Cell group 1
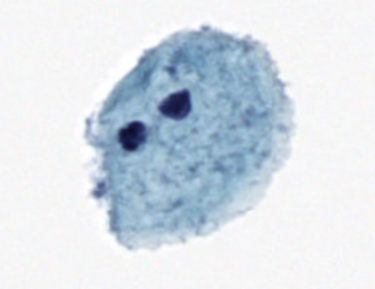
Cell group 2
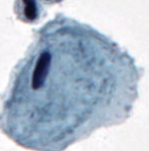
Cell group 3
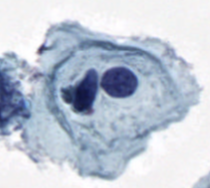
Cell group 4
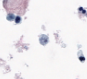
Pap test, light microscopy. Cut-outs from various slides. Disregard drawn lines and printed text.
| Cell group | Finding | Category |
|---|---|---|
| 1 | superficial squamous cell(s) | normal cellular component |
| 2 | intermediate squamous cell(s) | normal cellular component |
| 3 | ASC-US | epithelial cell abnormality, squamous |
| 4 | Trichomonas vaginalis | organism |